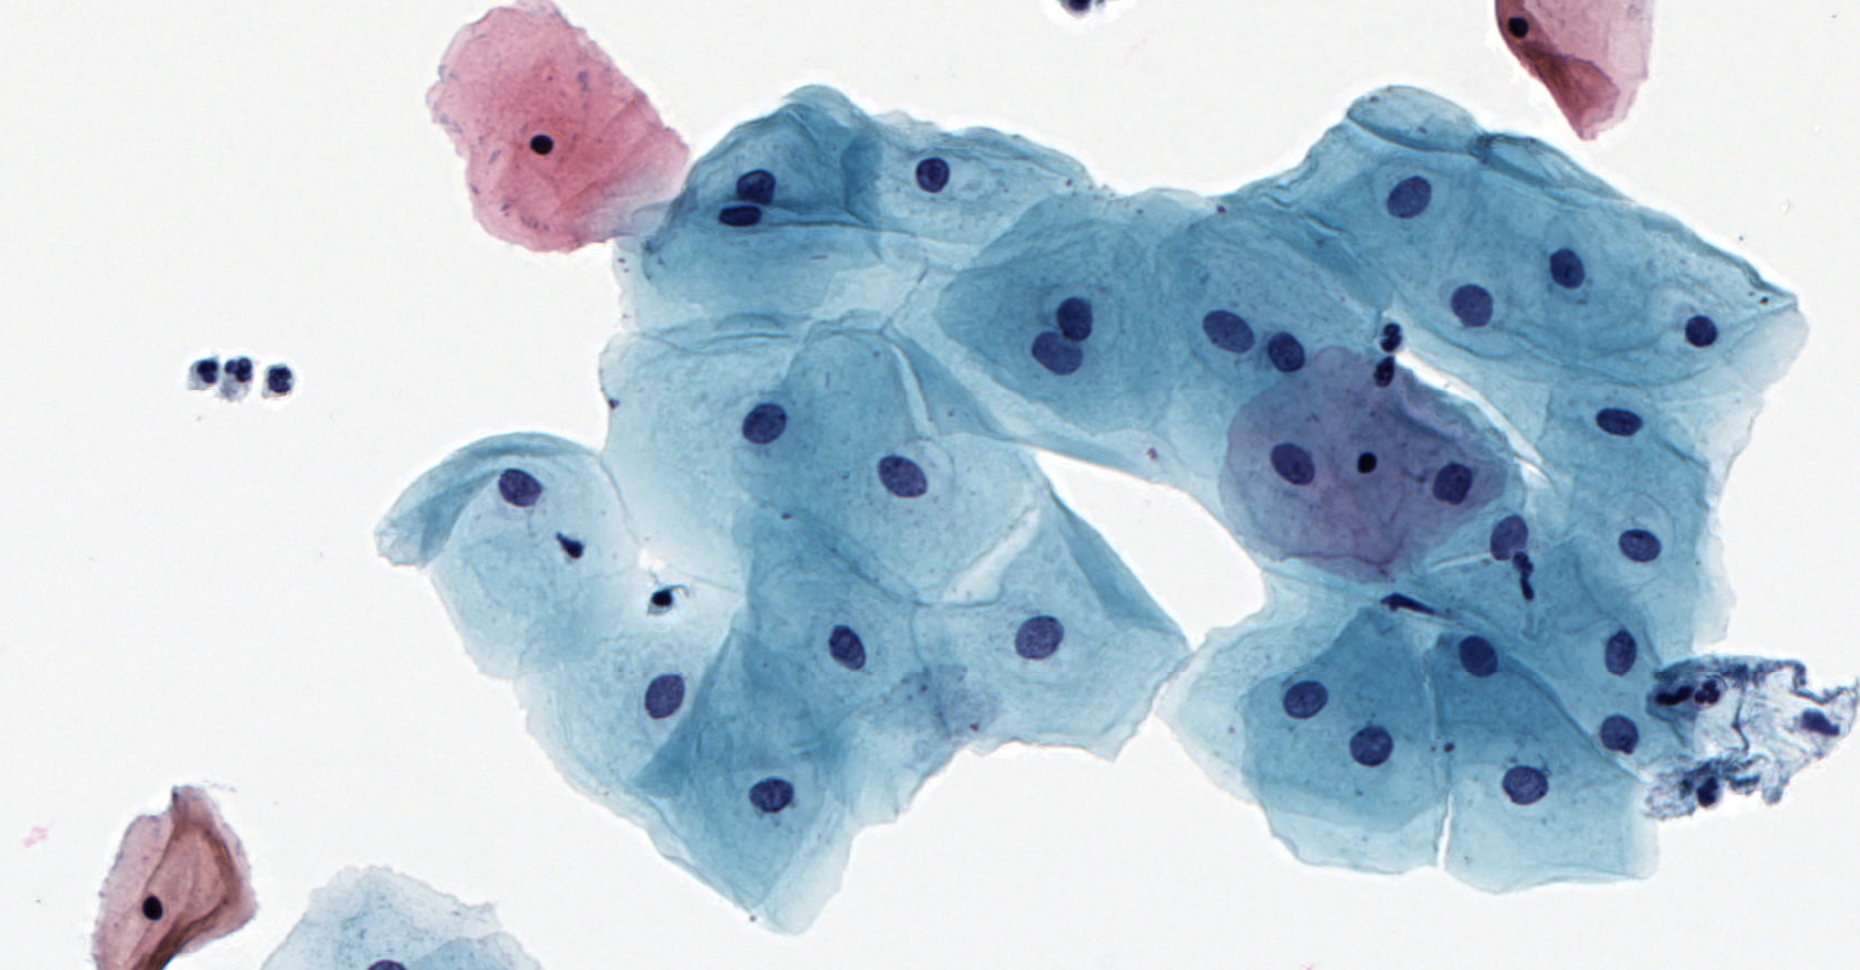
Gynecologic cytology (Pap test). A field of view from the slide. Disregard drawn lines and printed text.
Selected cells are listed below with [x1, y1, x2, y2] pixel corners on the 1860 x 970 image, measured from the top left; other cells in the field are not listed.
- [50, 757, 286, 970]: superficial squamous cell(s)
- [288, 416, 660, 696]: intermediate squamous cell(s)
- [325, 0, 719, 252]: superficial squamous cell(s)
- [542, 298, 927, 541]: intermediate squamous cell(s)
- [833, 504, 1230, 799]: intermediate squamous cell(s)
- [937, 178, 1219, 466]: intermediate squamous cell(s)
- [1215, 576, 1521, 906]: intermediate squamous cell(s)
- [1254, 49, 1807, 462]: intermediate squamous cell(s)
- [1300, 77, 1536, 309]: intermediate squamous cell(s)
- [1595, 182, 1788, 449]: intermediate squamous cell(s)